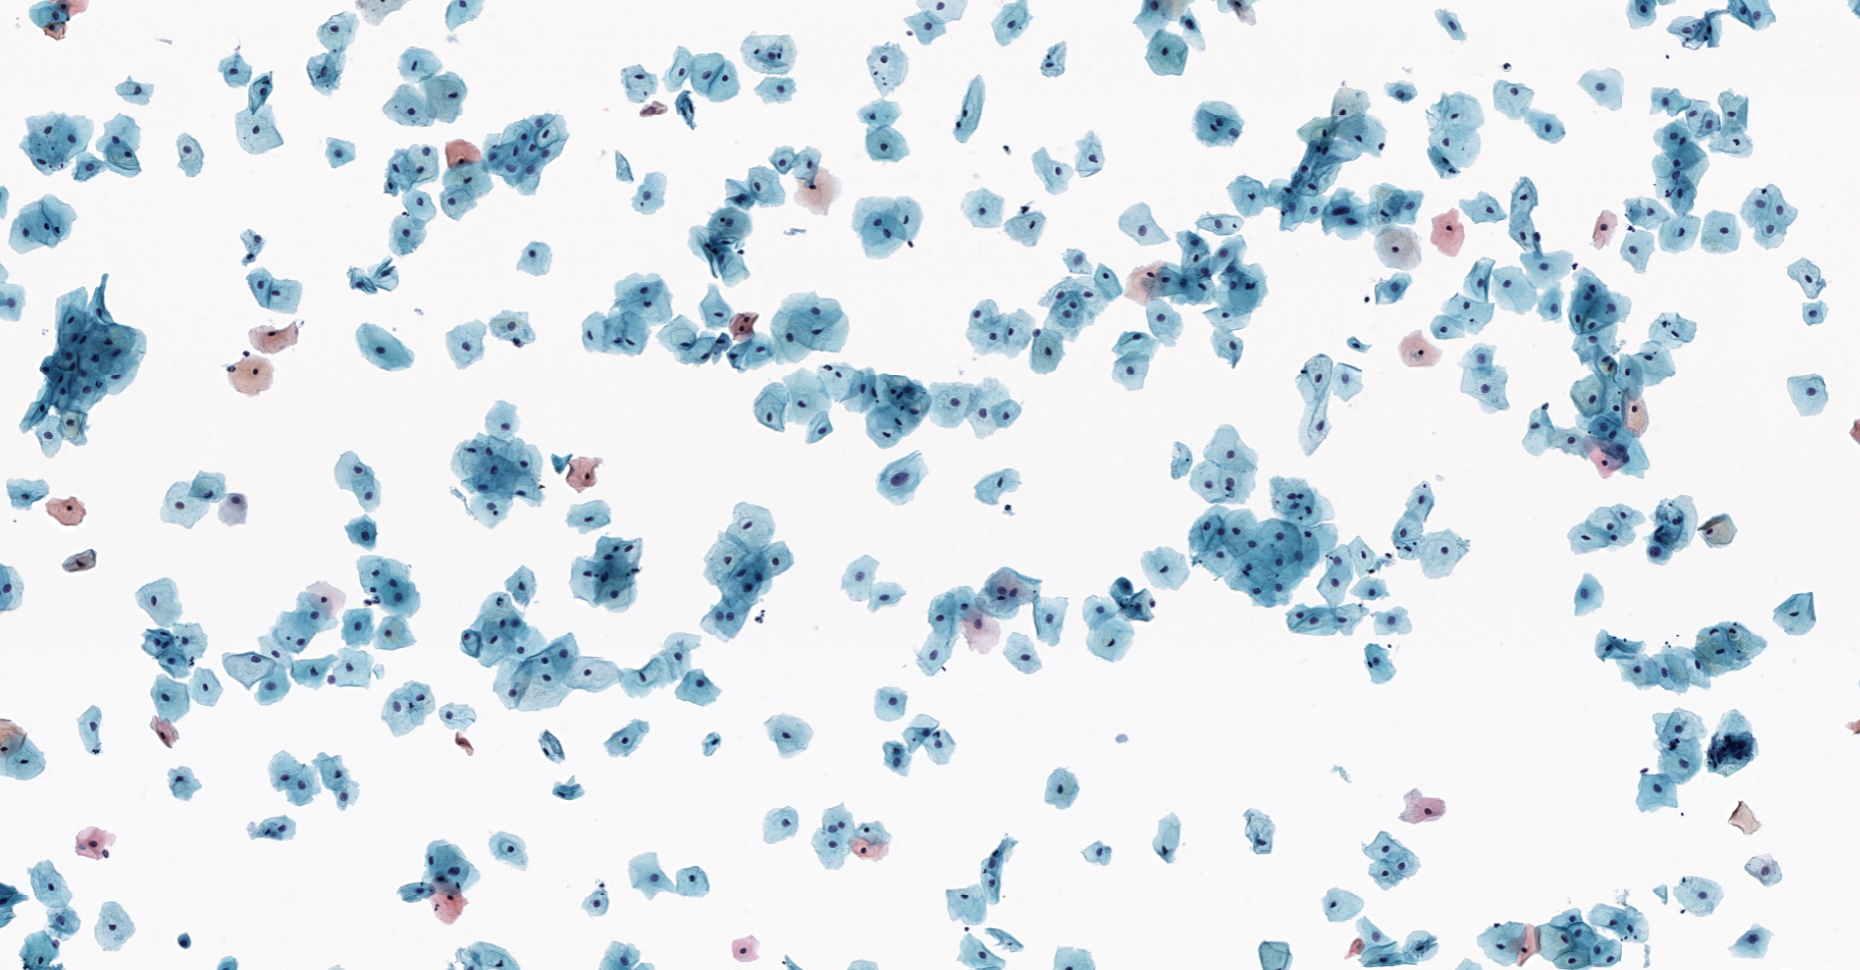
Pap test, light microscopy.
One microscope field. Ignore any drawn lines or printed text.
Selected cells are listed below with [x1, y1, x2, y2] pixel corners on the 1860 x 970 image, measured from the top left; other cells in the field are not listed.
1. ASC-US: [848, 436, 983, 532]